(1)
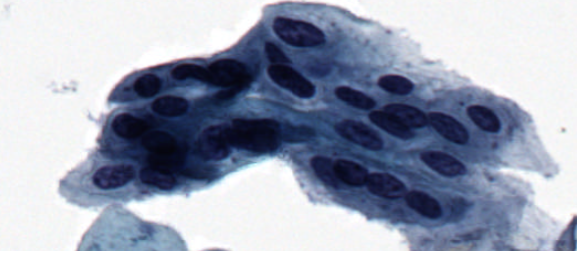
Gynecologic cytology (Pap test).
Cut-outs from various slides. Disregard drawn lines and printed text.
Seen here: HSIL (category: epithelial cell abnormality, squamous).
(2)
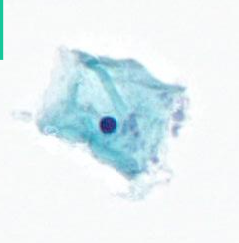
Seen here: superficial squamous cell(s) (category: normal cellular component).
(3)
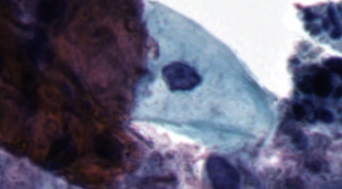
Read as intermediate squamous cell(s).
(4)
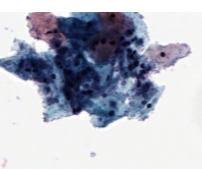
The finding here is shift in flora suggestive of bacterial vaginosis.
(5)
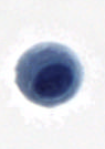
The finding here is parabasal cell(s).